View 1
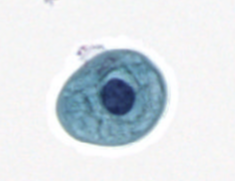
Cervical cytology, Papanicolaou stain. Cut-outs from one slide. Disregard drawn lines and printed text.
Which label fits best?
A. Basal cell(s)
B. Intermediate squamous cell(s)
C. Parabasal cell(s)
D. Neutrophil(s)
C. Parabasal cell(s)
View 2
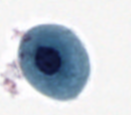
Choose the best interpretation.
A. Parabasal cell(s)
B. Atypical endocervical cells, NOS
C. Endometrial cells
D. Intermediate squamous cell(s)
A. Parabasal cell(s)
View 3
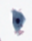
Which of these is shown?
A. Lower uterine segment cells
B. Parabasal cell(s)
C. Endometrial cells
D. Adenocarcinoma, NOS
B. Parabasal cell(s)